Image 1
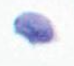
Cervical Pap test under the microscope.
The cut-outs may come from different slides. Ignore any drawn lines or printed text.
This shows lymphocyte(s).
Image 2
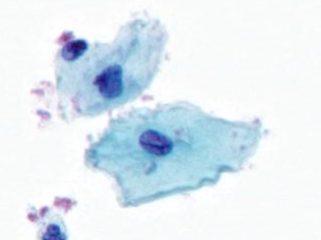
Seen here: intermediate squamous cell(s) (category: normal cellular component).
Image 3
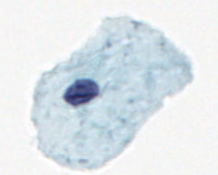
Intermediate squamous cell(s).
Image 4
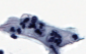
Read as polymorphonuclear neutrophil(s).